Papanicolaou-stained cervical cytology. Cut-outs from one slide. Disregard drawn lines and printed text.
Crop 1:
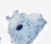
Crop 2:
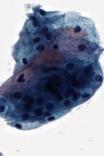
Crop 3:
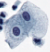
Crop 1: intermediate squamous cell(s)
Crop 2: atypical squamous cells of undetermined significance (ASC-US)
Crop 3: atypical squamous cells of undetermined significance (ASC-US)